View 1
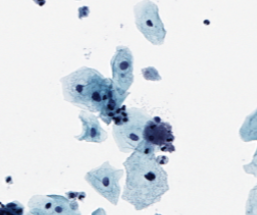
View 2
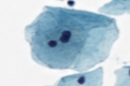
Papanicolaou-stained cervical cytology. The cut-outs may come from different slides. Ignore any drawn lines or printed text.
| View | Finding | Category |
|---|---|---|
| 1 | intermediate squamous cell(s) | normal cellular component |
| 2 | intermediate squamous cell(s) | normal cellular component |